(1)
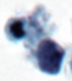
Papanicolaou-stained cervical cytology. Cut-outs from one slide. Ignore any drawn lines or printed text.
This shows intermediate squamous cell(s).
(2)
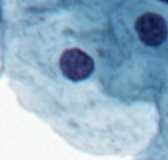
Read as intermediate squamous cell(s).
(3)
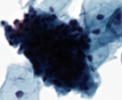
Interpretation: polymorphonuclear neutrophil(s).
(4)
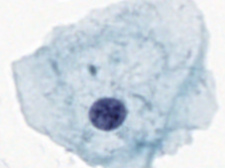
Intermediate squamous cell(s). Category: normal cellular component.
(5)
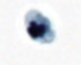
Interpretation: polymorphonuclear neutrophil(s).
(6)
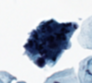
Read as polymorphonuclear neutrophil(s).